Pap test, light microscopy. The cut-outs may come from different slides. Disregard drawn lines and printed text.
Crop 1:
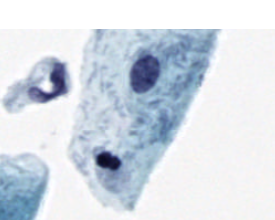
Interpretation: intermediate squamous cell(s).
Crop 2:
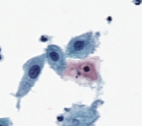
Seen here: squamous metaplasia (category: non-neoplastic finding).
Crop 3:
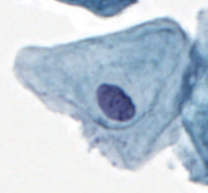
Intermediate squamous cell(s).